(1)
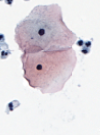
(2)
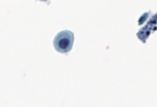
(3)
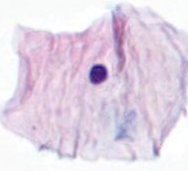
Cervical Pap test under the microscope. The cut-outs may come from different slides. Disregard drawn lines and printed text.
Image 1: superficial squamous cell(s)
Image 2: atypical squamous cells, cannot exclude HSIL (ASC-H)
Image 3: superficial squamous cell(s)